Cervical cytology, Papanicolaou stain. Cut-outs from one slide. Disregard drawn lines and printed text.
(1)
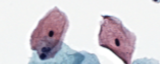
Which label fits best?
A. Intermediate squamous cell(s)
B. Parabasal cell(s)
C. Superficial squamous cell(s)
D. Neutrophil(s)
C. Superficial squamous cell(s)
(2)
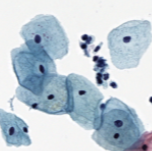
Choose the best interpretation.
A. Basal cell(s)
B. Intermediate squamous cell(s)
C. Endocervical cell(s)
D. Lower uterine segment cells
B. Intermediate squamous cell(s)
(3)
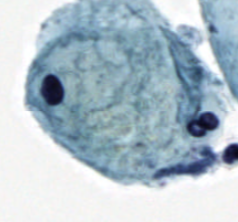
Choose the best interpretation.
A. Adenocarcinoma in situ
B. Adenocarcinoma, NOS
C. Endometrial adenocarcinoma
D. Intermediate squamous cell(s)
D. Intermediate squamous cell(s)